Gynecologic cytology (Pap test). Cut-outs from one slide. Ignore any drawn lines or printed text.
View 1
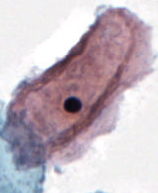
This shows superficial squamous cell(s).
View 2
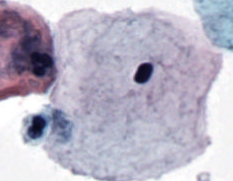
Read as superficial squamous cell(s).
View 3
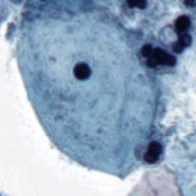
The finding here is superficial squamous cell(s).